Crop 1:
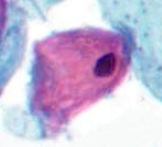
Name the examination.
Pap test, light microscopy.
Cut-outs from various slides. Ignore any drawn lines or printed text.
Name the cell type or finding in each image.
The finding here is superficial squamous cell(s).
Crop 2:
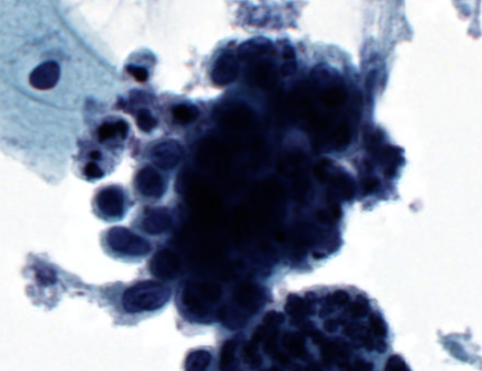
ASC-H. Category: epithelial cell abnormality, squamous.
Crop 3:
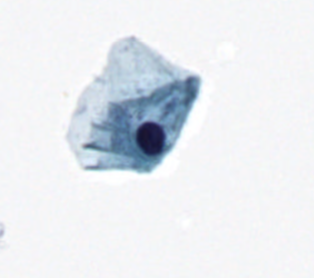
Seen here: superficial squamous cell(s) (category: normal cellular component).
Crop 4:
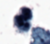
Atypical glandular cells, NOS. Category: epithelial cell abnormality, glandular.
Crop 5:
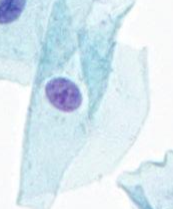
Intermediate squamous cell(s).
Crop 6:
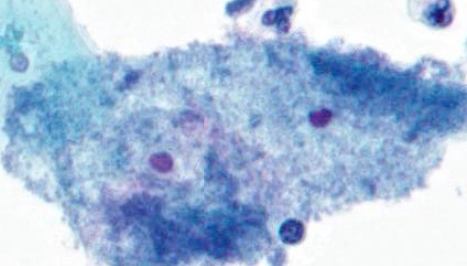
Seen here: Gardnerella vaginalis (shift in flora suggestive of bacterial vaginosis) (category: organism).